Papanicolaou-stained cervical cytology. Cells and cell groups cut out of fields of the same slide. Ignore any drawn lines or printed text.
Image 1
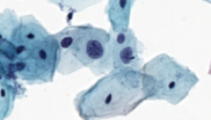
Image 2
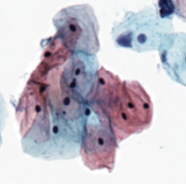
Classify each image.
Image 1: low-grade squamous intraepithelial lesion (LSIL)
Image 2: superficial squamous cell(s)